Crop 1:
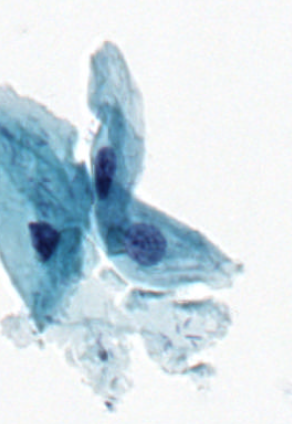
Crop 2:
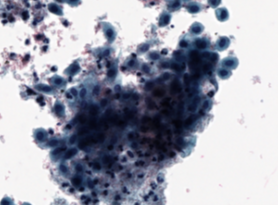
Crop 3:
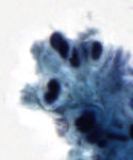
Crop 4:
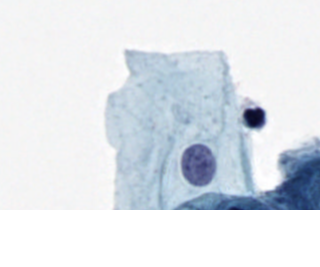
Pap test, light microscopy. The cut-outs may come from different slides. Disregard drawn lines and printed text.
{"crop_1": "intermediate squamous cell(s)", "crop_2": "parabasal cell(s)", "crop_3": "neutrophil(s)", "crop_4": "intermediate squamous cell(s)"}